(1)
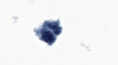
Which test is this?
Cervical cytology, Papanicolaou stain.
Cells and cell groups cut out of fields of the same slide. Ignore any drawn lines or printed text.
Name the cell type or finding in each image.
Atypical glandular cells, favor neoplastic (AGC-FN). Category: epithelial cell abnormality, glandular.
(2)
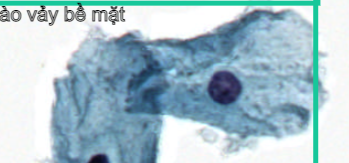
The finding here is intermediate squamous cell(s).
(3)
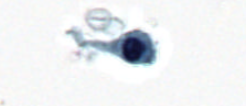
Squamous metaplasia.
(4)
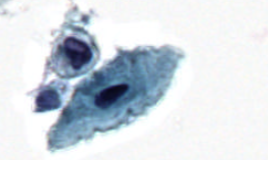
The finding here is superficial squamous cell(s).